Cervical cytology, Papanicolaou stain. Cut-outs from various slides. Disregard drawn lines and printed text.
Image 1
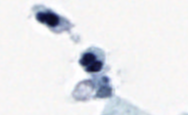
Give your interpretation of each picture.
This shows neutrophil(s).
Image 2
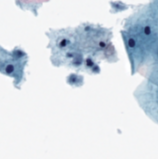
This shows Trichomonas vaginalis.
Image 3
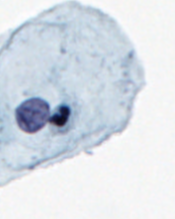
Read as intermediate squamous cell(s).
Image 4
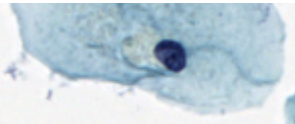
The finding here is intermediate squamous cell(s).
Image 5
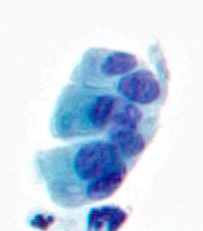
The finding here is endocervical cell(s).